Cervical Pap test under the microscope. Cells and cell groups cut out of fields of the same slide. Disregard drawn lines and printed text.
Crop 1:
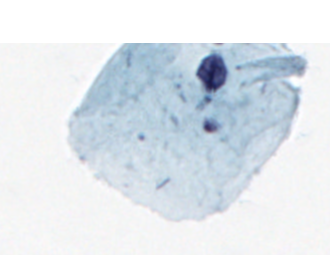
Finding: intermediate squamous cell(s)
Category: normal cellular component
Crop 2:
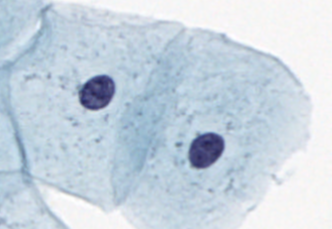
Finding: intermediate squamous cell(s)
Category: normal cellular component
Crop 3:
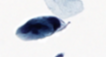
Finding: atypical squamous cells, cannot exclude HSIL (ASC-H)
Category: epithelial cell abnormality, squamous
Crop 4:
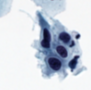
Finding: atypical squamous cells, cannot exclude HSIL (ASC-H)
Category: epithelial cell abnormality, squamous
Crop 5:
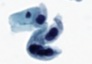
Finding: atypical squamous cells, cannot exclude HSIL (ASC-H)
Category: epithelial cell abnormality, squamous